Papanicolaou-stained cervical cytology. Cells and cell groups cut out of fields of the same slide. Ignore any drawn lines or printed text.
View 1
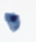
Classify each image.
Read as squamous metaplasia.
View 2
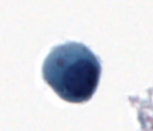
This shows squamous metaplasia.
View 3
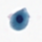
Squamous metaplasia.
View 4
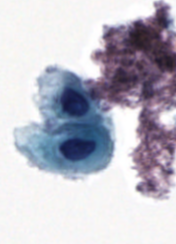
Read as squamous metaplasia.
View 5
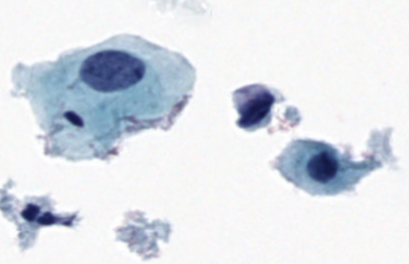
This shows squamous metaplasia.
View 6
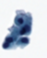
The finding here is squamous metaplasia.
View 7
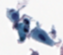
Squamous metaplasia. Category: non-neoplastic finding.
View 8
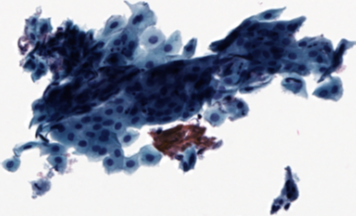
Read as squamous metaplasia.